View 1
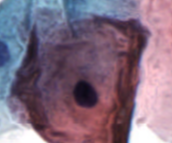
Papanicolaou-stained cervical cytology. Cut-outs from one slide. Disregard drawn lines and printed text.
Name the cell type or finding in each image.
Read as superficial squamous cell(s).
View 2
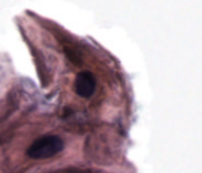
The finding here is superficial squamous cell(s).